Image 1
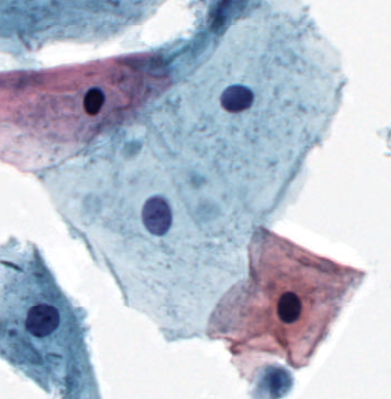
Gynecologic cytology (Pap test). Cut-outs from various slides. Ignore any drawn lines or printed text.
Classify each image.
Shift in flora suggestive of bacterial vaginosis. Category: organism.
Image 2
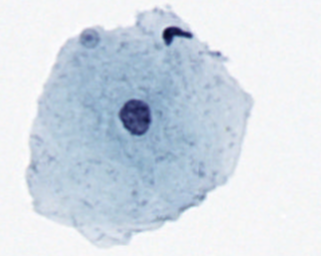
Intermediate squamous cell(s). Category: normal cellular component.
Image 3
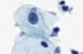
Interpretation: squamous metaplasia.
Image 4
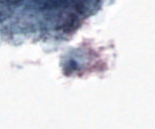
Trichomonas vaginalis. Category: organism.